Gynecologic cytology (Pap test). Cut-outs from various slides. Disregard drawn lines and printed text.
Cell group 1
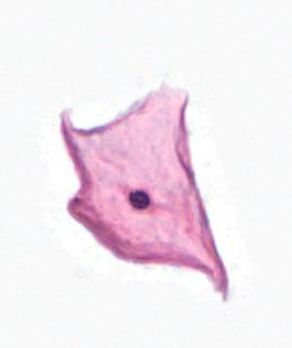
Superficial squamous cell(s).
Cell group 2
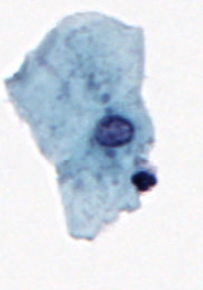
Intermediate squamous cell(s). Category: normal cellular component.
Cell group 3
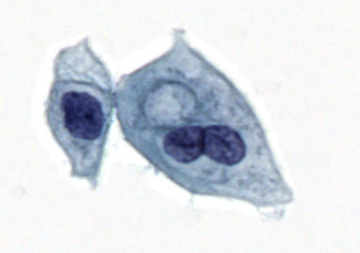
Seen here: LSIL (category: epithelial cell abnormality, squamous).
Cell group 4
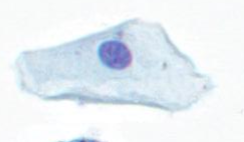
Seen here: intermediate squamous cell(s) (category: normal cellular component).
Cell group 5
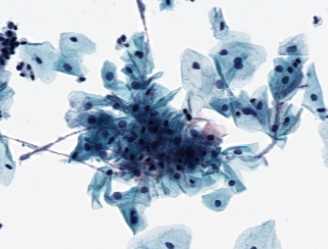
This shows fungal organisms morphologically consistent with Candida spp.
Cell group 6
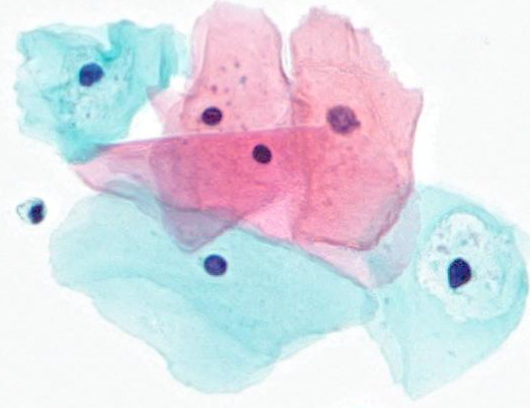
Seen here: superficial squamous cell(s) (category: normal cellular component).
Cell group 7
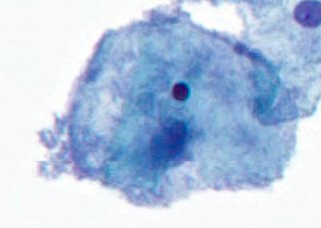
Interpretation: Gardnerella vaginalis (shift in flora suggestive of bacterial vaginosis).
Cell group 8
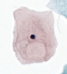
Superficial squamous cell(s). Category: normal cellular component.